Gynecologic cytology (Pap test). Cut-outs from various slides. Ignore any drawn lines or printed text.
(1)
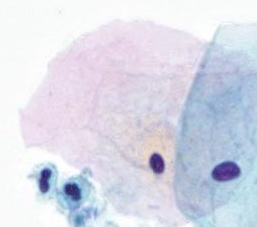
Interpretation: superficial squamous cell(s).
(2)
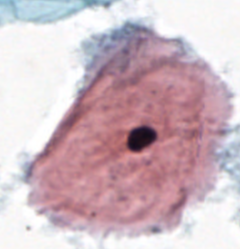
Interpretation: superficial squamous cell(s).
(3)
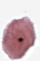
Superficial squamous cell(s).
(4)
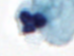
Neutrophil(s).
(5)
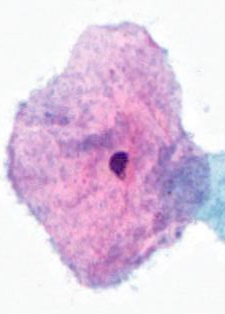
Shift in flora suggestive of bacterial vaginosis. Category: organism.